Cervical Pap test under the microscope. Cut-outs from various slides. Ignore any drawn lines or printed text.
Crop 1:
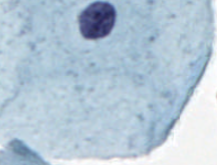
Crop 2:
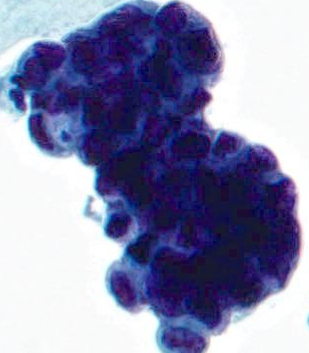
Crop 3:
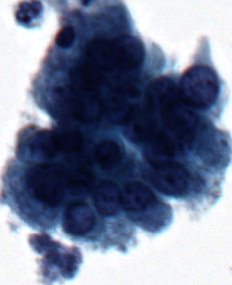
Crop 1: intermediate squamous cell(s)
Crop 2: HSIL
Crop 3: endocervical cell(s)